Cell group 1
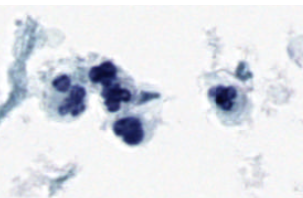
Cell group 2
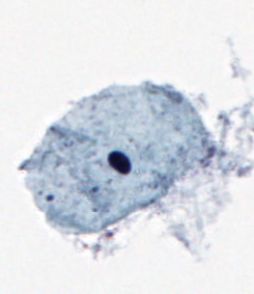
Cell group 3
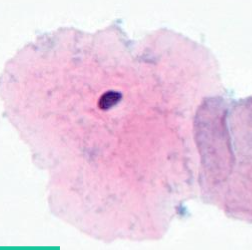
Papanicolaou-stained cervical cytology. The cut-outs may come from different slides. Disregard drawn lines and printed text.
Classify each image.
Cell group 1: polymorphonuclear neutrophil(s)
Cell group 2: intermediate squamous cell(s)
Cell group 3: superficial squamous cell(s)